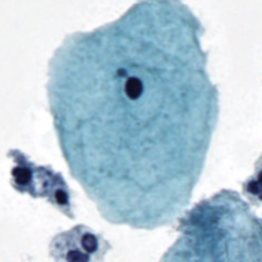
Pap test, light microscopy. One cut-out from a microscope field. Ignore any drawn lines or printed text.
Read as superficial squamous cell(s).